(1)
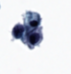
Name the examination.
Pap test, light microscopy.
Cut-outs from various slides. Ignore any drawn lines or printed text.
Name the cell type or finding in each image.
Interpretation: low-grade squamous intraepithelial lesion (LSIL).
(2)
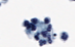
Read as polymorphonuclear neutrophil(s).
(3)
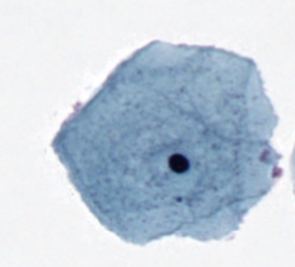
Superficial squamous cell(s). Category: normal cellular component.
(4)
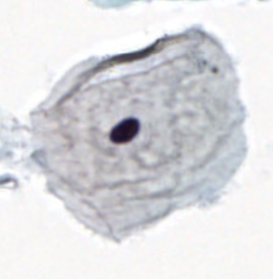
Superficial squamous cell(s).
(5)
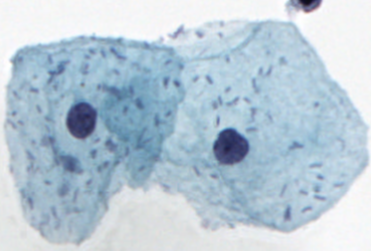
Seen here: intermediate squamous cell(s) (category: normal cellular component).